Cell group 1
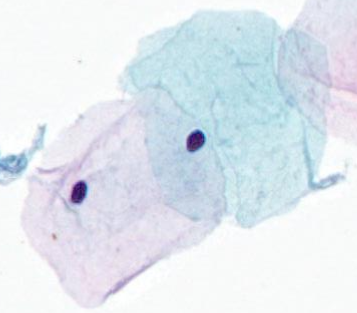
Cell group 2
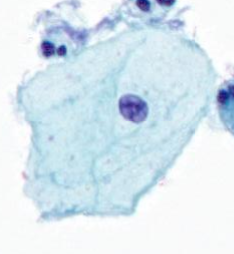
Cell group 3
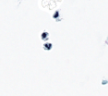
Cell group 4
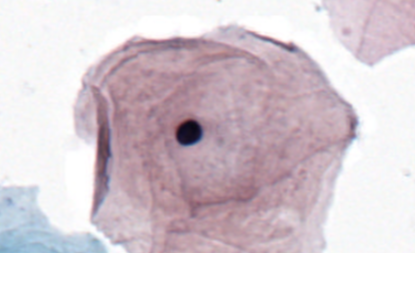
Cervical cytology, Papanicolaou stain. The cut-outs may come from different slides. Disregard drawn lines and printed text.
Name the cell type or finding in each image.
Cell group 1: superficial squamous cell(s)
Cell group 2: intermediate squamous cell(s)
Cell group 3: polymorphonuclear neutrophil(s)
Cell group 4: superficial squamous cell(s)